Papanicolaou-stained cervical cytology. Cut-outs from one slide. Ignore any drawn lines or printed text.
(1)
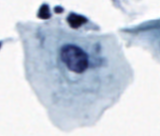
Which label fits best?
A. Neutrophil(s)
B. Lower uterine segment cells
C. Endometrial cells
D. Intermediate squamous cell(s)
D. Intermediate squamous cell(s)
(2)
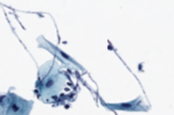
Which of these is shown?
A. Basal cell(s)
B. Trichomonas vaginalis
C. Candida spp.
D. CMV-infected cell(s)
C. Candida spp.